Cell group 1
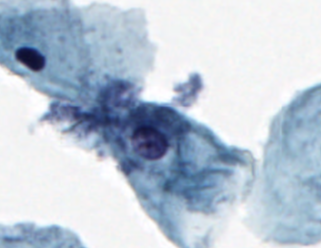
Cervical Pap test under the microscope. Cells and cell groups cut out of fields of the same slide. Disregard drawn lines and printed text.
Seen here: intermediate squamous cell(s) (category: normal cellular component).
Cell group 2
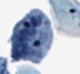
Read as Gardnerella vaginalis (shift in flora suggestive of bacterial vaginosis).